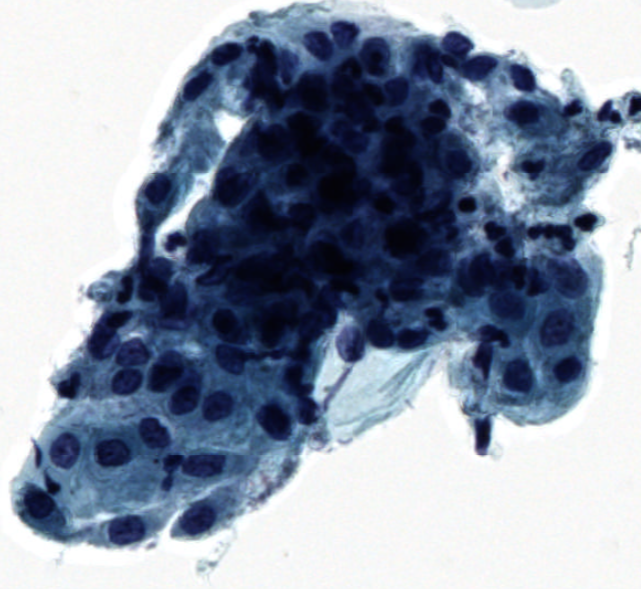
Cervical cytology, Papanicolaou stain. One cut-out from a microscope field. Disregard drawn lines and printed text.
Read as squamous metaplasia.